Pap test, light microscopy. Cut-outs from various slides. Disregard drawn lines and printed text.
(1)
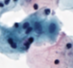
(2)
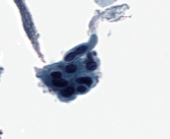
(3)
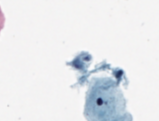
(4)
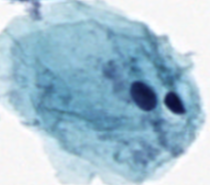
Image 1: squamous metaplasia
Image 2: high-grade squamous intraepithelial lesion (HSIL)
Image 3: Trichomonas vaginalis
Image 4: superficial squamous cell(s)